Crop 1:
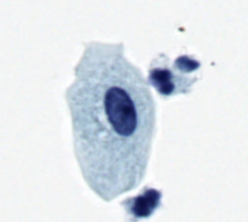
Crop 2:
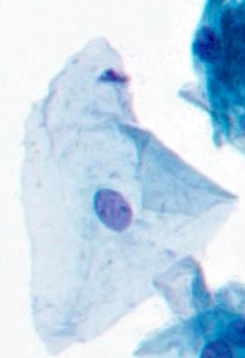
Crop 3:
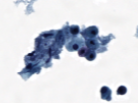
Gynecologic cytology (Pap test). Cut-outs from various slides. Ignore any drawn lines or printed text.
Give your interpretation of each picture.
Crop 1: intermediate squamous cell(s)
Crop 2: intermediate squamous cell(s)
Crop 3: parabasal cell(s)